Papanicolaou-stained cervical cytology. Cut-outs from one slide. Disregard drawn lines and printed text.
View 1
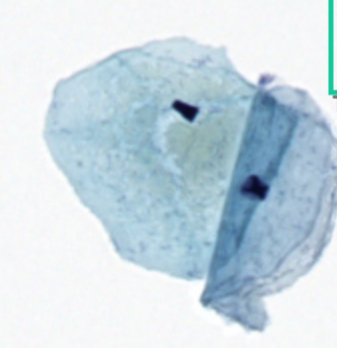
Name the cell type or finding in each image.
Seen here: superficial squamous cell(s) (category: normal cellular component).
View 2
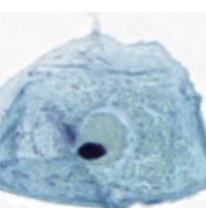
Interpretation: superficial squamous cell(s).
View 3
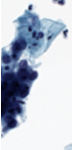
The finding here is ASC-H.
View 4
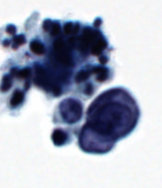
High-grade squamous intraepithelial lesion (HSIL).
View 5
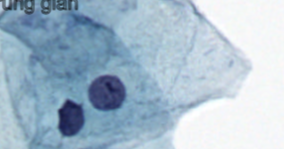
Intermediate squamous cell(s). Category: normal cellular component.